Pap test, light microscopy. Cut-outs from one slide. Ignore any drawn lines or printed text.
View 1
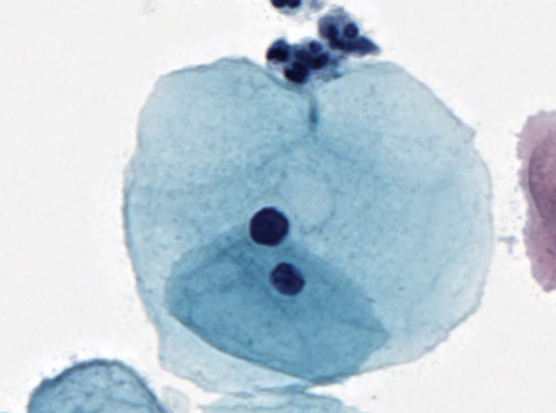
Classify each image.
This shows intermediate squamous cell(s).
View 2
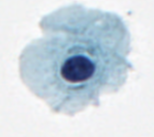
Read as intermediate squamous cell(s).
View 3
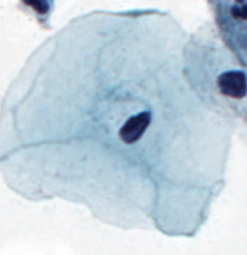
Superficial squamous cell(s).
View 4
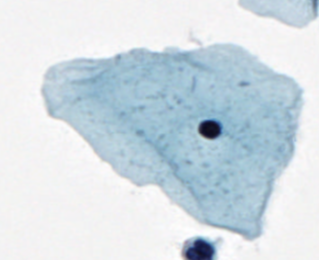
Read as superficial squamous cell(s).